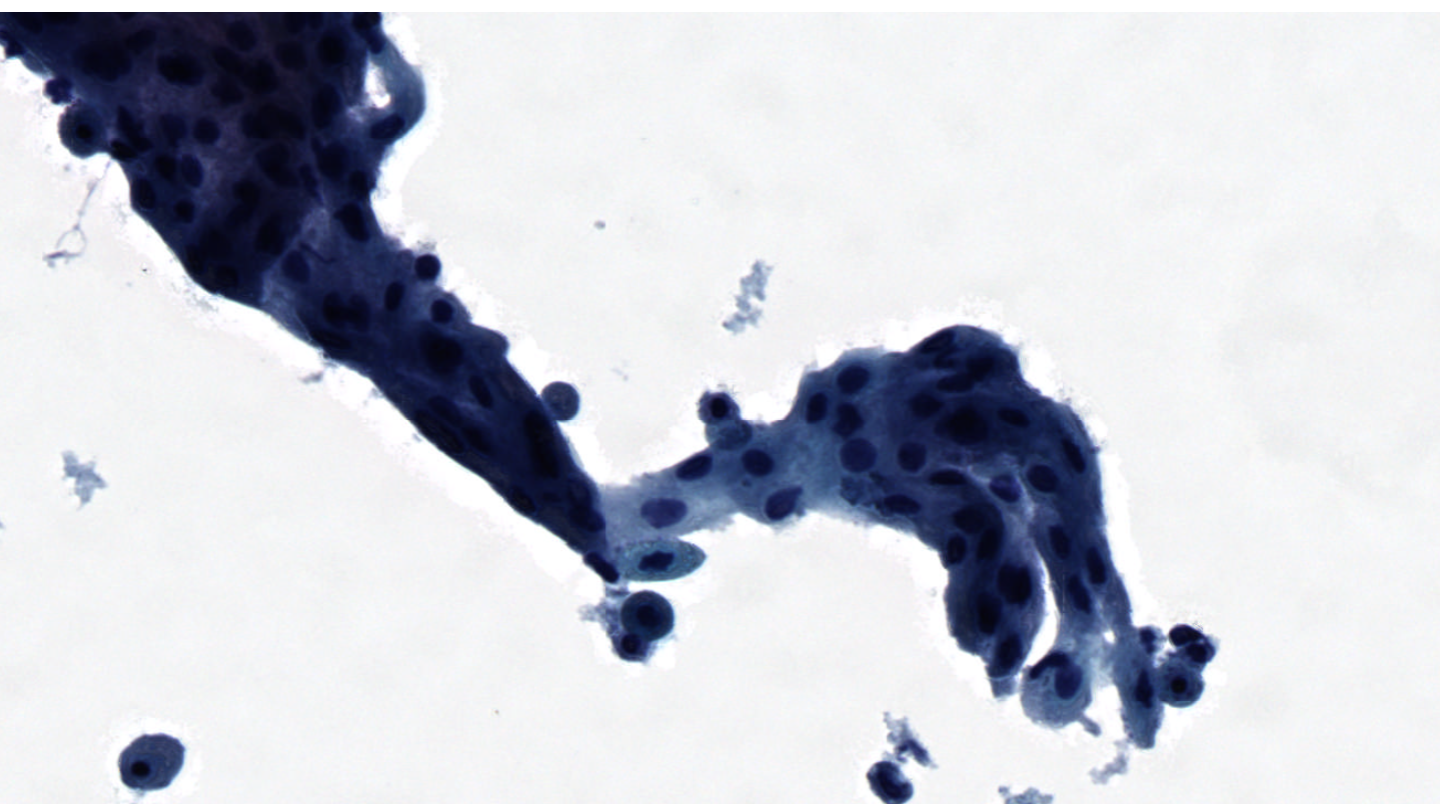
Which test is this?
Gynecologic cytology (Pap test).
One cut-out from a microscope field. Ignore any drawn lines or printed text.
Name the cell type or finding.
Seen here: parabasal cell(s) (category: normal cellular component).